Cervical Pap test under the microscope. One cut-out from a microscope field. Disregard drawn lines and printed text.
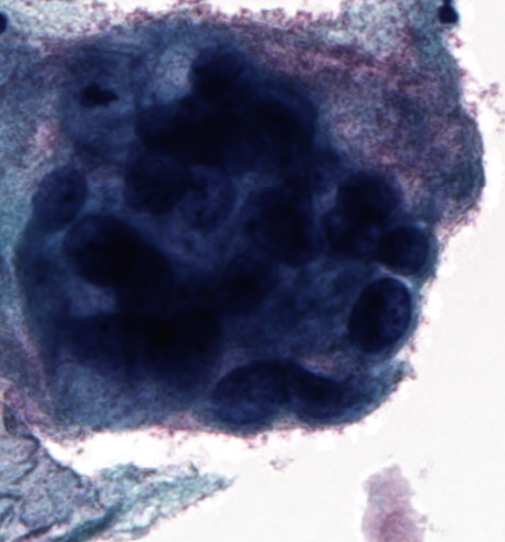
{"finding": "adenocarcinoma, NOS", "category": "epithelial cell abnormality, glandular"}